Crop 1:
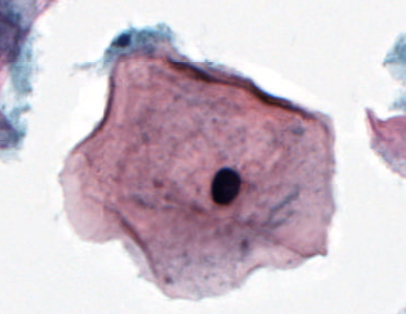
Gynecologic cytology (Pap test).
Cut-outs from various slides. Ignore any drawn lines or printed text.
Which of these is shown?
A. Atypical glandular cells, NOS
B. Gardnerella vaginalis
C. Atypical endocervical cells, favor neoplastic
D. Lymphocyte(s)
B. Gardnerella vaginalis
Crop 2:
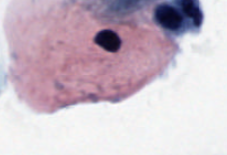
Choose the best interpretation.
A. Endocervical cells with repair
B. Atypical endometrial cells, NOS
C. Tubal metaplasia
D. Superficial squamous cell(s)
D. Superficial squamous cell(s)
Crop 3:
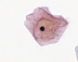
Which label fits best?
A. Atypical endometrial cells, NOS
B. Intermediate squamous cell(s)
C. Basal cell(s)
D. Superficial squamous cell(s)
D. Superficial squamous cell(s)